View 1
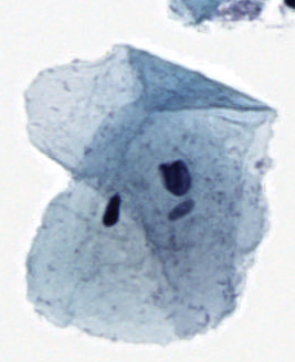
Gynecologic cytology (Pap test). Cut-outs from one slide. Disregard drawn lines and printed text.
Finding: intermediate squamous cell(s)
Category: normal cellular component
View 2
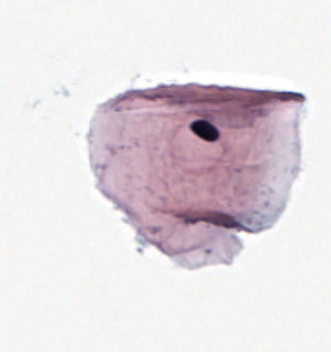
Finding: superficial squamous cell(s)
Category: normal cellular component
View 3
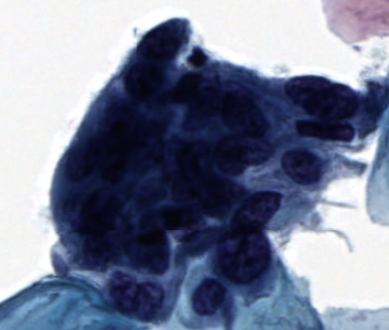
Finding: endocervical cell(s)
Category: normal cellular component
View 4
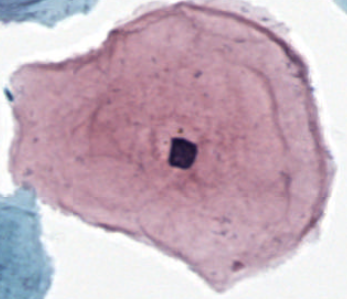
Finding: superficial squamous cell(s)
Category: normal cellular component